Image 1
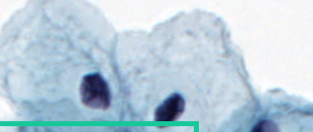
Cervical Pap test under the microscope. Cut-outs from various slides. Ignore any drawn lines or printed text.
{"finding": "intermediate squamous cell(s)", "category": "normal cellular component"}
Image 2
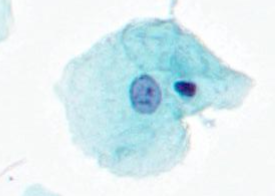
{"finding": "intermediate squamous cell(s)", "category": "normal cellular component"}
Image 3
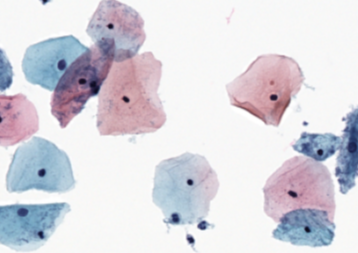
{"finding": "superficial squamous cell(s)", "category": "normal cellular component"}
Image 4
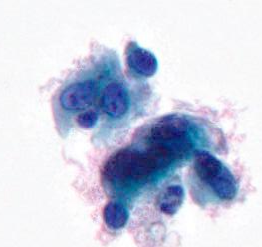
{"finding": "HSIL", "category": "epithelial cell abnormality, squamous"}
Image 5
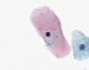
{"finding": "superficial squamous cell(s)", "category": "normal cellular component"}
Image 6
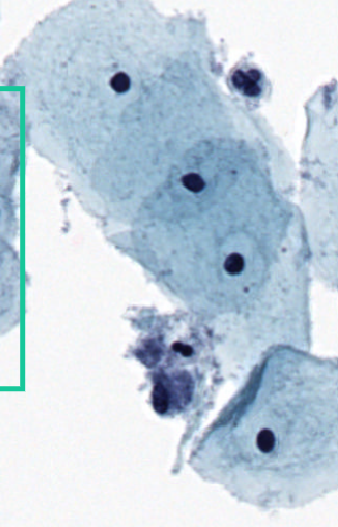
{"finding": "superficial squamous cell(s)", "category": "normal cellular component"}
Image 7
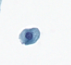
{"finding": "parabasal cell(s)", "category": "normal cellular component"}
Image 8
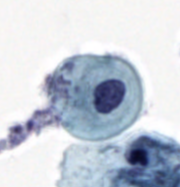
{"finding": "parabasal cell(s)", "category": "normal cellular component"}